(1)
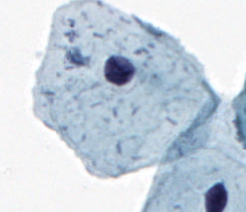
Cervical cytology, Papanicolaou stain.
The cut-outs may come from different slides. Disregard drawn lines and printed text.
This shows superficial squamous cell(s).
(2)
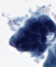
Endocervical cell(s). Category: normal cellular component.
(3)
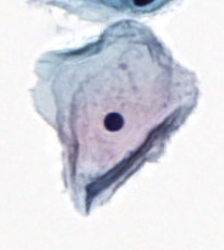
Seen here: superficial squamous cell(s) (category: normal cellular component).
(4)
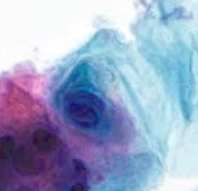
Atypical squamous cells of undetermined significance (ASC-US). Category: epithelial cell abnormality, squamous.
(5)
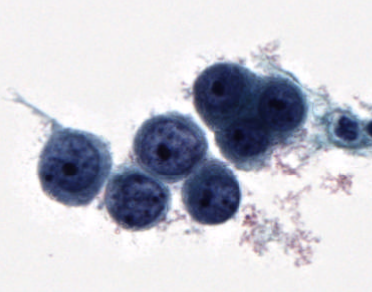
The finding here is atypical glandular cells, favor neoplastic (AGC-FN).
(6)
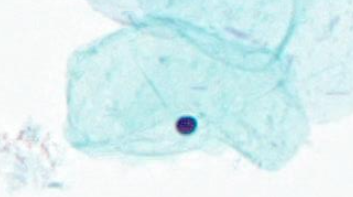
Superficial squamous cell(s). Category: normal cellular component.
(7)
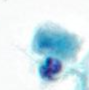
Trichomonas vaginalis. Category: organism.
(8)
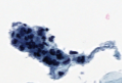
Neutrophil(s).